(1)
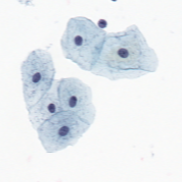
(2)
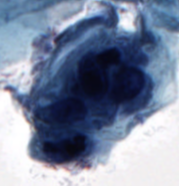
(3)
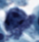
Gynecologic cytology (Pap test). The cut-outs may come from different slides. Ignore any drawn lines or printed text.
Image 1: intermediate squamous cell(s)
Image 2: atypical squamous cells of undetermined significance (ASC-US)
Image 3: shift in flora suggestive of bacterial vaginosis